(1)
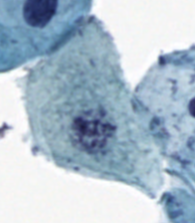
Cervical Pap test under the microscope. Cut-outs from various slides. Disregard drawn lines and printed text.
Pregnancy-associated change.
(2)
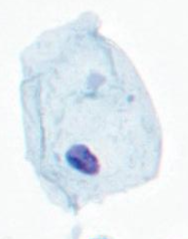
Intermediate squamous cell(s).
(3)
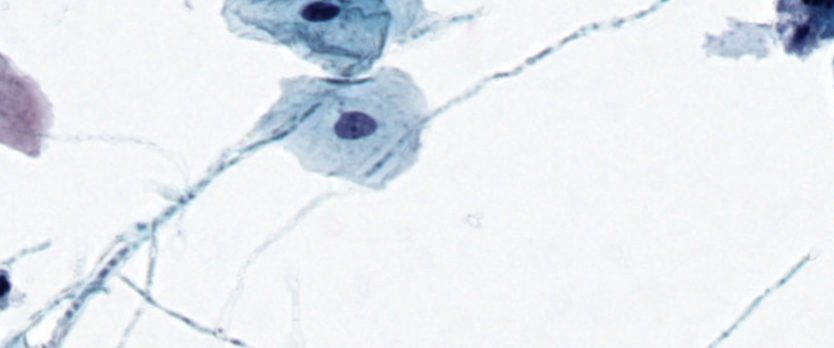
The finding here is fungal organisms morphologically consistent with Candida spp.
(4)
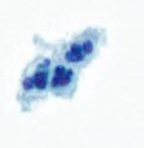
Neutrophil(s).